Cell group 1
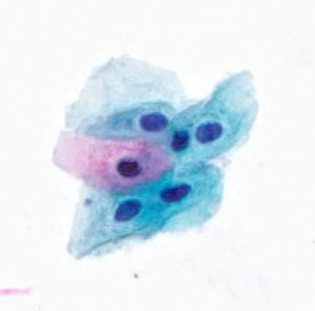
Gynecologic cytology (Pap test).
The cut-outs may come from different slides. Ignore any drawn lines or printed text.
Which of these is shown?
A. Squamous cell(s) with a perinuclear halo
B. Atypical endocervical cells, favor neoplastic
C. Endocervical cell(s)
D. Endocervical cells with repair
A. Squamous cell(s) with a perinuclear halo
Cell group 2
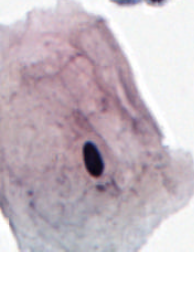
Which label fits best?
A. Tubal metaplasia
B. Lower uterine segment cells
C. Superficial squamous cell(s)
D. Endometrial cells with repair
C. Superficial squamous cell(s)